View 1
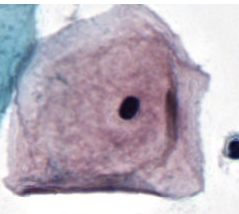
Cervical Pap test under the microscope.
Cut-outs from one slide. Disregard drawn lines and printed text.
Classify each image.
Superficial squamous cell(s).
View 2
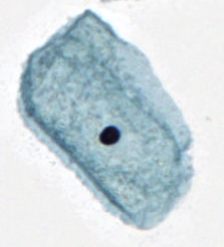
Interpretation: superficial squamous cell(s).
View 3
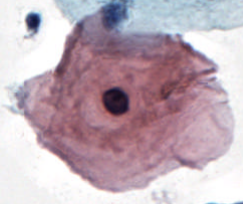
This shows superficial squamous cell(s).
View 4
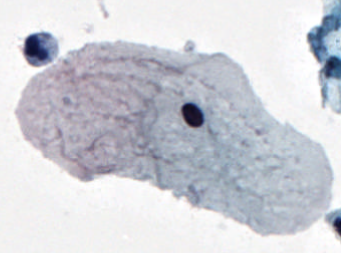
Superficial squamous cell(s).
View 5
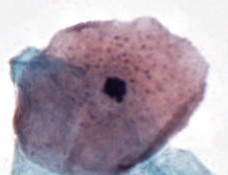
Interpretation: superficial squamous cell(s).
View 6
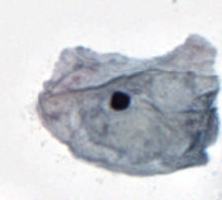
This shows superficial squamous cell(s).